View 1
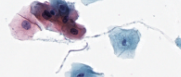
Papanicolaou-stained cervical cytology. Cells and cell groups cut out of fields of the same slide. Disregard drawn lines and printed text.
Finding: fungal organisms morphologically consistent with Candida spp.
Category: organism
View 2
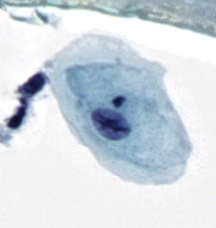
Finding: intermediate squamous cell(s)
Category: normal cellular component